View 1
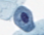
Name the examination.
Cervical cytology, Papanicolaou stain.
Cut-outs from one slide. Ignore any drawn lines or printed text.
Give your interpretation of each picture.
Interpretation: squamous metaplasia.
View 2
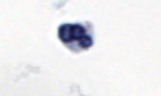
Interpretation: polymorphonuclear neutrophil(s).
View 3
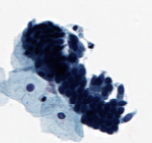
Interpretation: endocervical cell(s).
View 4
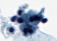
Seen here: squamous metaplasia (category: non-neoplastic finding).
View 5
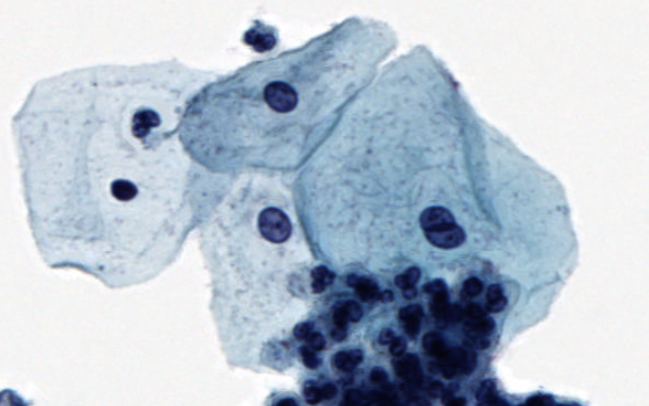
Intermediate squamous cell(s).
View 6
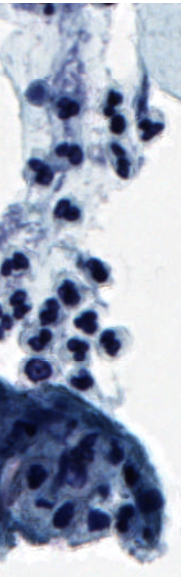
Read as polymorphonuclear neutrophil(s).
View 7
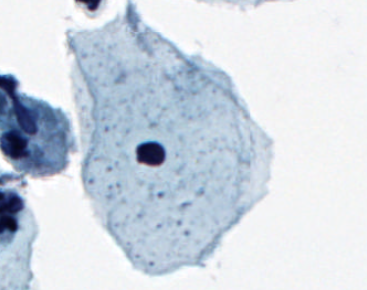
Superficial squamous cell(s).
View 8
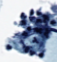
Read as polymorphonuclear neutrophil(s).